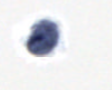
Papanicolaou-stained cervical cytology.
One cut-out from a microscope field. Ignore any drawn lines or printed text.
This shows Trichomonas vaginalis.